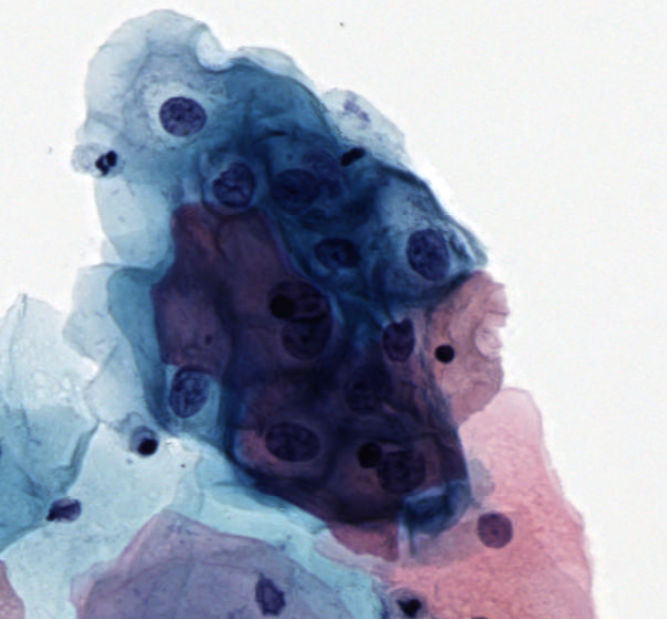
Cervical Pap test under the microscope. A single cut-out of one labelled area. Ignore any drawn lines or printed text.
{"finding": "LSIL", "category": "epithelial cell abnormality, squamous"}